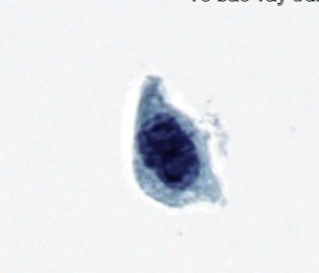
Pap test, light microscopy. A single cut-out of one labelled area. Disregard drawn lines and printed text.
Read as HSIL.